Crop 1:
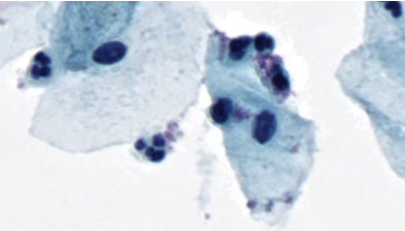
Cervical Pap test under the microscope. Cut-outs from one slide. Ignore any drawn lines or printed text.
Interpretation: intermediate squamous cell(s).
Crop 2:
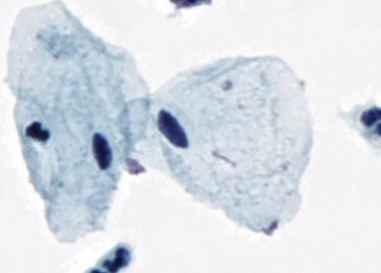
Intermediate squamous cell(s).
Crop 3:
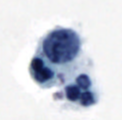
Histiocyte(s).
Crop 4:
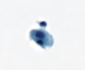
Read as squamous metaplasia.
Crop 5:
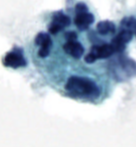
The finding here is squamous metaplasia.